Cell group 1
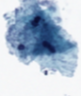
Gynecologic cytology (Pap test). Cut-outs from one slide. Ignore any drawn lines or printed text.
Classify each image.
Interpretation: shift in flora suggestive of bacterial vaginosis.
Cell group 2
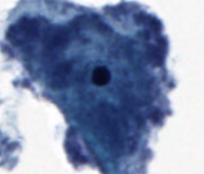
The finding here is shift in flora suggestive of bacterial vaginosis.
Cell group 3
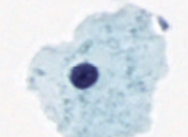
Superficial squamous cell(s).